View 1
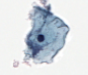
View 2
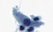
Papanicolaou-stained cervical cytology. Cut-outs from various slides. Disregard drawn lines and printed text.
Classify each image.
View 1: intermediate squamous cell(s)
View 2: atypical squamous cells of undetermined significance (ASC-US)